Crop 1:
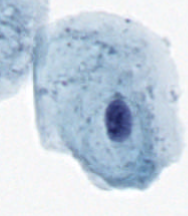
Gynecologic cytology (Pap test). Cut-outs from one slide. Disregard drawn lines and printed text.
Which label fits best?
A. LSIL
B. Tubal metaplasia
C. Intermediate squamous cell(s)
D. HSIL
C. Intermediate squamous cell(s)
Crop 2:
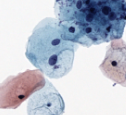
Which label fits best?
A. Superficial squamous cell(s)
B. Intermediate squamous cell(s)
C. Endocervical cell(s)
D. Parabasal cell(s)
B. Intermediate squamous cell(s)